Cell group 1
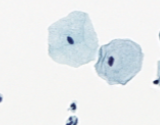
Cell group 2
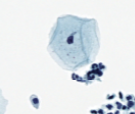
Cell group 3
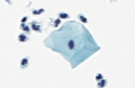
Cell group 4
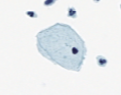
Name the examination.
Pap test, light microscopy.
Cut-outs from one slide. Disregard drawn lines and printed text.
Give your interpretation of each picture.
Cell group 1: intermediate squamous cell(s)
Cell group 2: intermediate squamous cell(s)
Cell group 3: intermediate squamous cell(s)
Cell group 4: superficial squamous cell(s)